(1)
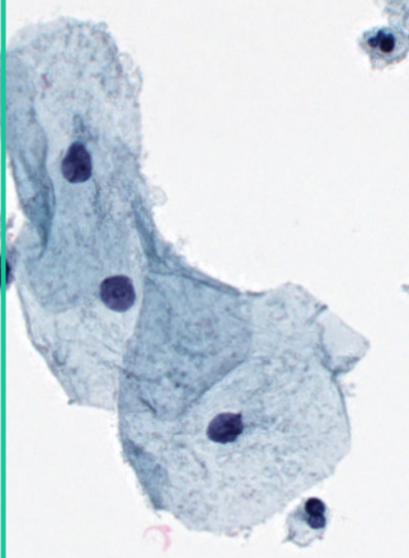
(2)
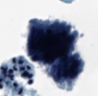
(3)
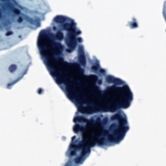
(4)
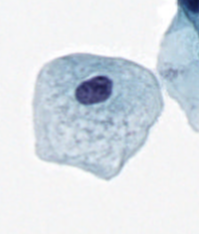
Gynecologic cytology (Pap test).
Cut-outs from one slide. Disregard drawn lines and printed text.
Image 1: intermediate squamous cell(s)
Image 2: endocervical cell(s)
Image 3: endocervical cell(s)
Image 4: intermediate squamous cell(s)